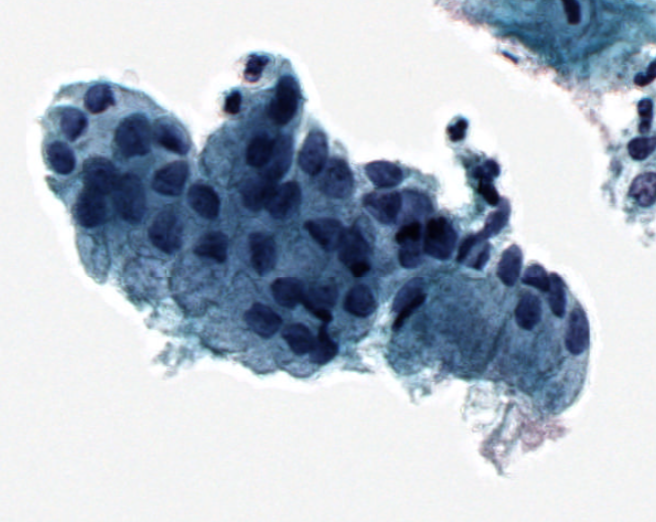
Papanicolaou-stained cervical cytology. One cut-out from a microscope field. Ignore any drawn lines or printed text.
Endocervical cell(s).